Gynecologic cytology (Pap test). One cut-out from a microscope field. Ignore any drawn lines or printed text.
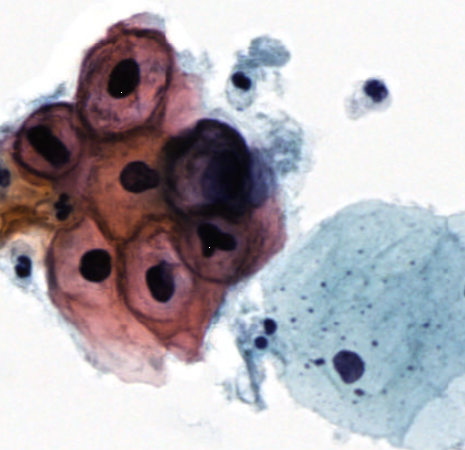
{"finding": "LSIL", "category": "epithelial cell abnormality, squamous"}